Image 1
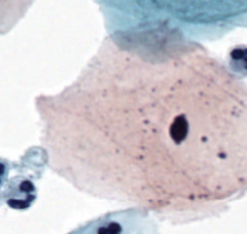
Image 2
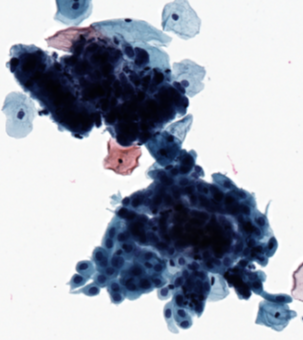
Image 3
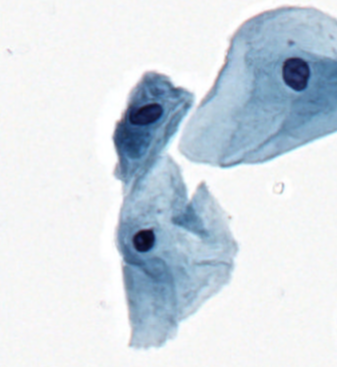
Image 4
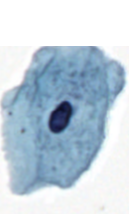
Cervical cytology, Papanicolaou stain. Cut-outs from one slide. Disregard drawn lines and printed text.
Image 1: superficial squamous cell(s)
Image 2: adenocarcinoma in situ (AIS)
Image 3: intermediate squamous cell(s)
Image 4: intermediate squamous cell(s)